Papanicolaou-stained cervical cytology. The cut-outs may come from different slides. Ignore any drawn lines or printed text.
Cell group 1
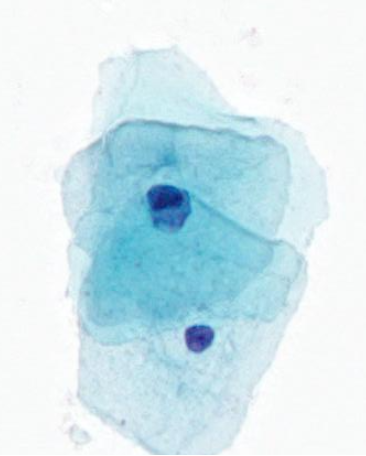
Seen here: intermediate squamous cell(s) (category: normal cellular component).
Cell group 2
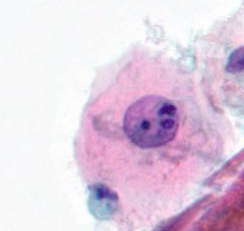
The finding here is squamous cell carcinoma.